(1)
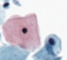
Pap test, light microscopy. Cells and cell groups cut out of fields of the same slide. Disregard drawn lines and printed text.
Interpretation: superficial squamous cell(s).
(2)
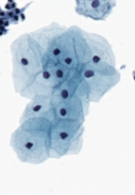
Seen here: superficial squamous cell(s) (category: normal cellular component).
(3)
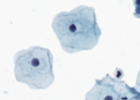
Superficial squamous cell(s).
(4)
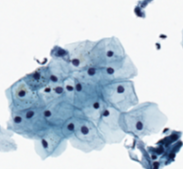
Read as superficial squamous cell(s).
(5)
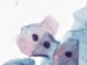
Superficial squamous cell(s).